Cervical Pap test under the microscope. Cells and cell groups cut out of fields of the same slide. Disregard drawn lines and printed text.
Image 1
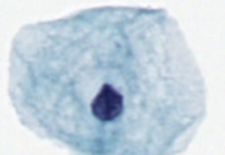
Finding: intermediate squamous cell(s)
Category: normal cellular component
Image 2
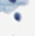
Finding: Trichomonas vaginalis
Category: organism
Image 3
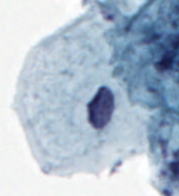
Finding: intermediate squamous cell(s)
Category: normal cellular component